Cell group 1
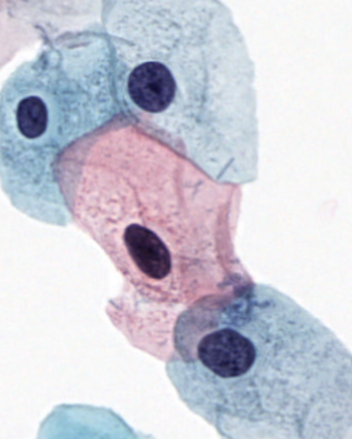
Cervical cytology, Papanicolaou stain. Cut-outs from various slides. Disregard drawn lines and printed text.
Read as ASC-US.
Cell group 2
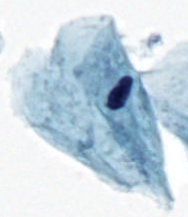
Read as intermediate squamous cell(s).
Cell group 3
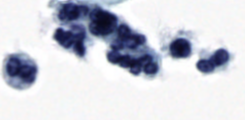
Polymorphonuclear neutrophil(s).